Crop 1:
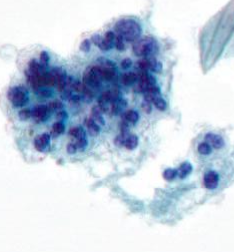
Cervical Pap test under the microscope.
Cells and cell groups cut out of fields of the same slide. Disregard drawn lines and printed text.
This shows neutrophil(s).
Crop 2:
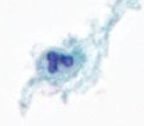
The finding here is neutrophil(s).
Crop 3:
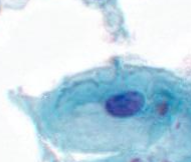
Interpretation: intermediate squamous cell(s).
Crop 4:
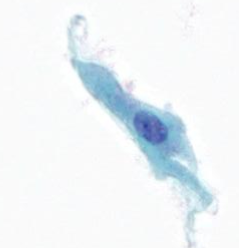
Interpretation: atypical squamous cells of undetermined significance (ASC-US).
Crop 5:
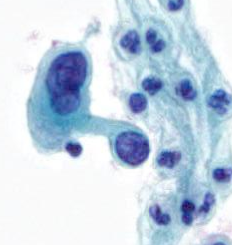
Squamous cell carcinoma (SCC). Category: epithelial cell abnormality, squamous.
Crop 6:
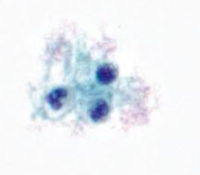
Interpretation: neutrophil(s).
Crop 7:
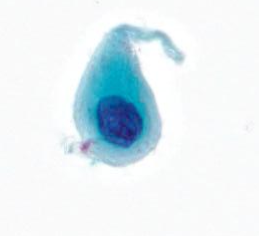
This shows atypical squamous cells of undetermined significance (ASC-US).
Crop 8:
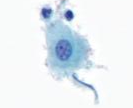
Interpretation: squamous metaplasia.